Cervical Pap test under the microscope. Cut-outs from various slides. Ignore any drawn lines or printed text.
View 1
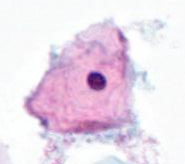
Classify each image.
Superficial squamous cell(s).
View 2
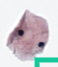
Interpretation: superficial squamous cell(s).
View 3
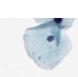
This shows intermediate squamous cell(s).
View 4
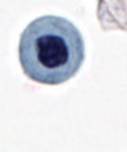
Interpretation: HSIL.
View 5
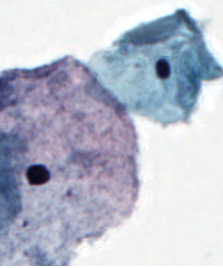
Superficial squamous cell(s). Category: normal cellular component.
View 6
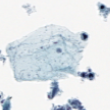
Intermediate squamous cell(s).